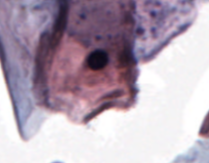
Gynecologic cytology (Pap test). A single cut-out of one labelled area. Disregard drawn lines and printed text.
This shows superficial squamous cell(s).